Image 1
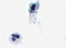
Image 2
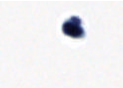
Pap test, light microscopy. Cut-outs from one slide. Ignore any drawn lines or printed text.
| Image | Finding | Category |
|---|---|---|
| 1 | neutrophil(s) | - |
| 2 | neutrophil(s) | - |